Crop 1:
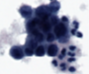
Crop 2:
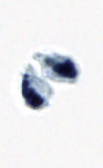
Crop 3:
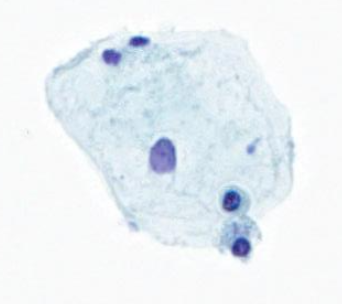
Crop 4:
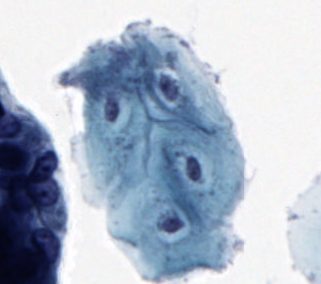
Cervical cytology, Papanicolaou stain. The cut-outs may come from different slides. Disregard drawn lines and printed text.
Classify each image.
Crop 1: HSIL
Crop 2: neutrophil(s)
Crop 3: intermediate squamous cell(s)
Crop 4: squamous cell(s) with a perinuclear halo